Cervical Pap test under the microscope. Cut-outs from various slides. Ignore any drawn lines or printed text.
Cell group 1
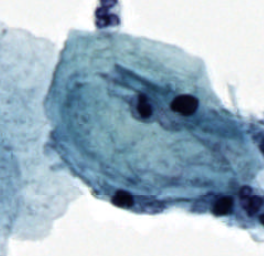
Finding: intermediate squamous cell(s)
Category: normal cellular component
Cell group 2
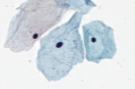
Finding: superficial squamous cell(s)
Category: normal cellular component
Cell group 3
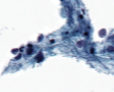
Finding: neutrophil(s)
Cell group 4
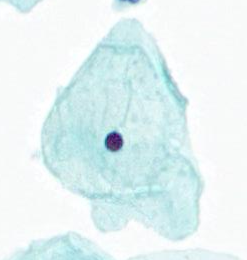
Finding: superficial squamous cell(s)
Category: normal cellular component
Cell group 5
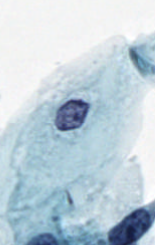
Finding: intermediate squamous cell(s)
Category: normal cellular component
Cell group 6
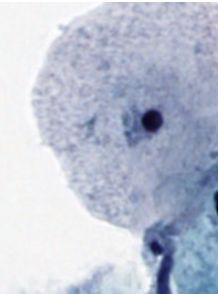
Finding: Gardnerella vaginalis (shift in flora suggestive of bacterial vaginosis)
Category: organism